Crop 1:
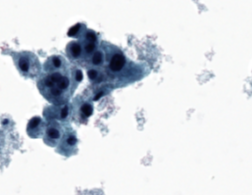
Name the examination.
Cervical cytology, Papanicolaou stain.
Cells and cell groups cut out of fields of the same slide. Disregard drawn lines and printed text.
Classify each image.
This shows atypical endocervical cells, NOS.
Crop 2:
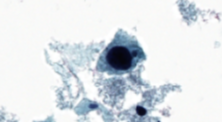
Seen here: atypical endocervical cells, NOS (category: epithelial cell abnormality, glandular).